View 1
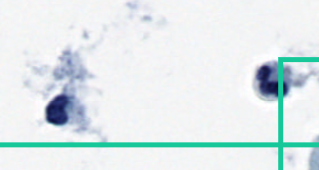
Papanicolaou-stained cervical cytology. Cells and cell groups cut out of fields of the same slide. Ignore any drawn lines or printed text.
This shows polymorphonuclear neutrophil(s).
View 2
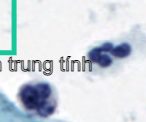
Interpretation: polymorphonuclear neutrophil(s).
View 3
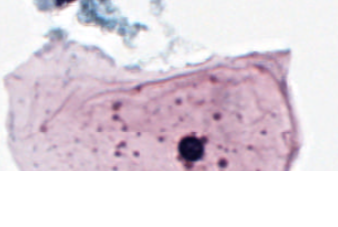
This shows superficial squamous cell(s).